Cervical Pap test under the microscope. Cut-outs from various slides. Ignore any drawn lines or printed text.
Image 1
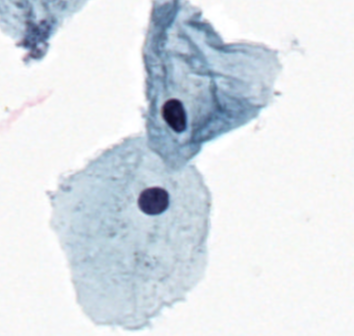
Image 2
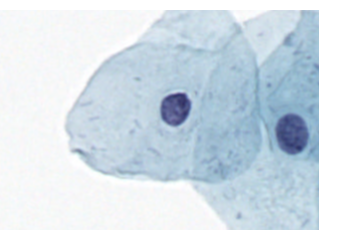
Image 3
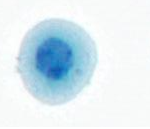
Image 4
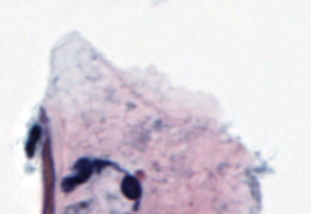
Image 1: intermediate squamous cell(s)
Image 2: intermediate squamous cell(s)
Image 3: parabasal cell(s)
Image 4: superficial squamous cell(s)